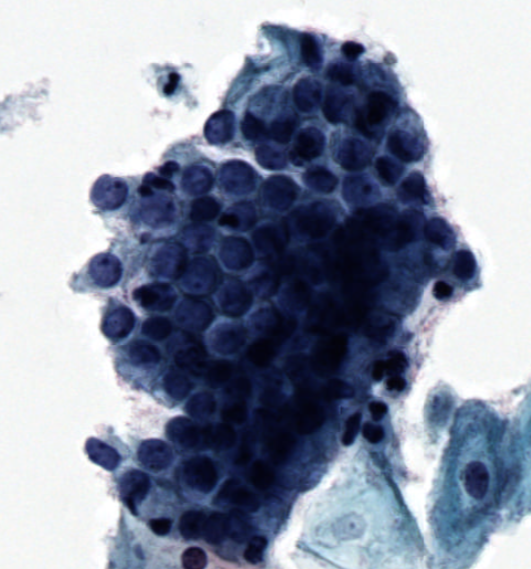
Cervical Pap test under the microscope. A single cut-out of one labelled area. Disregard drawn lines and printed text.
This shows endocervical glandular cell(s).